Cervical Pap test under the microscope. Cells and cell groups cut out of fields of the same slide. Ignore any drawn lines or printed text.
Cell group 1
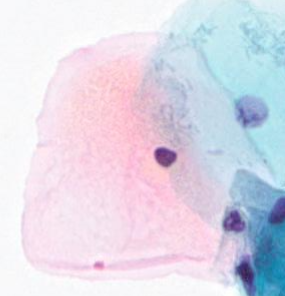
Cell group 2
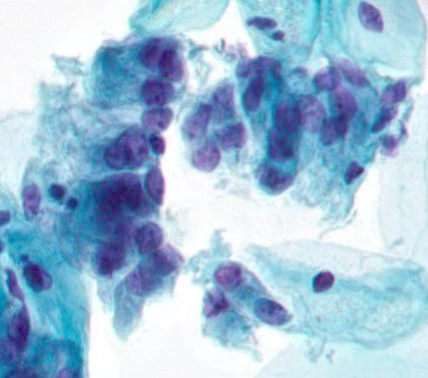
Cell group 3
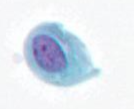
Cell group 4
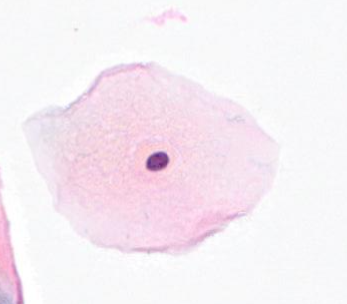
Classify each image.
Cell group 1: superficial squamous cell(s)
Cell group 2: endocervical cell(s)
Cell group 3: squamous metaplasia
Cell group 4: superficial squamous cell(s)